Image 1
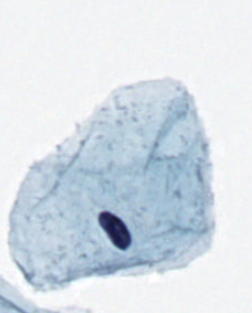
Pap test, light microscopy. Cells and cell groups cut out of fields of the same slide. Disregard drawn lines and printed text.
Intermediate squamous cell(s). Category: normal cellular component.
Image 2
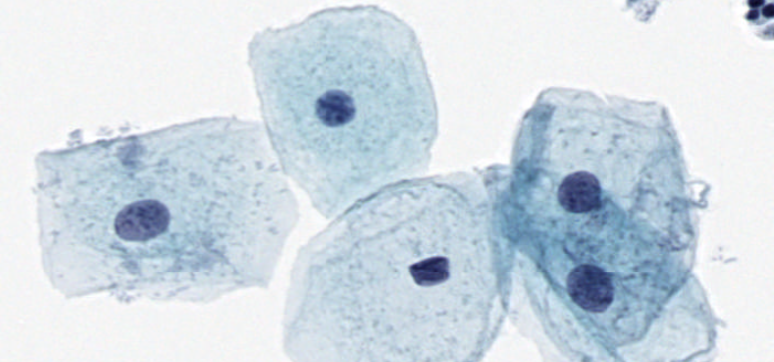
Read as intermediate squamous cell(s).
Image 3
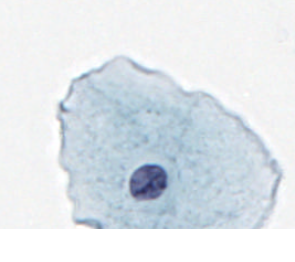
Seen here: intermediate squamous cell(s) (category: normal cellular component).
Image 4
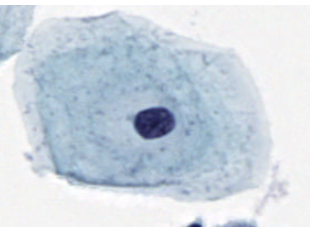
This shows intermediate squamous cell(s).
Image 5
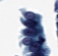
Read as endocervical cell(s).
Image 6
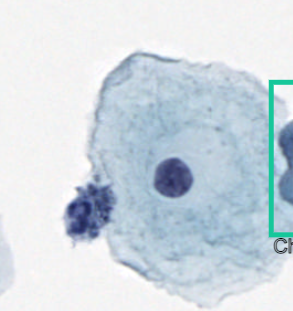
Interpretation: intermediate squamous cell(s).